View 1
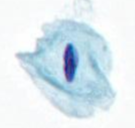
Cervical cytology, Papanicolaou stain.
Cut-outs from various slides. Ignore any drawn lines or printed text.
{"finding": "intermediate squamous cell(s)", "category": "normal cellular component"}
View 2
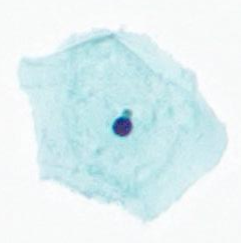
{"finding": "superficial squamous cell(s)", "category": "normal cellular component"}
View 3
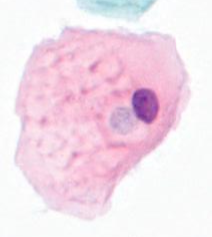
{"finding": "superficial squamous cell(s)", "category": "normal cellular component"}
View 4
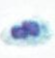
{"finding": "neutrophil(s)"}
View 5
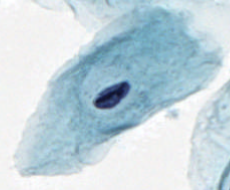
{"finding": "intermediate squamous cell(s)", "category": "normal cellular component"}